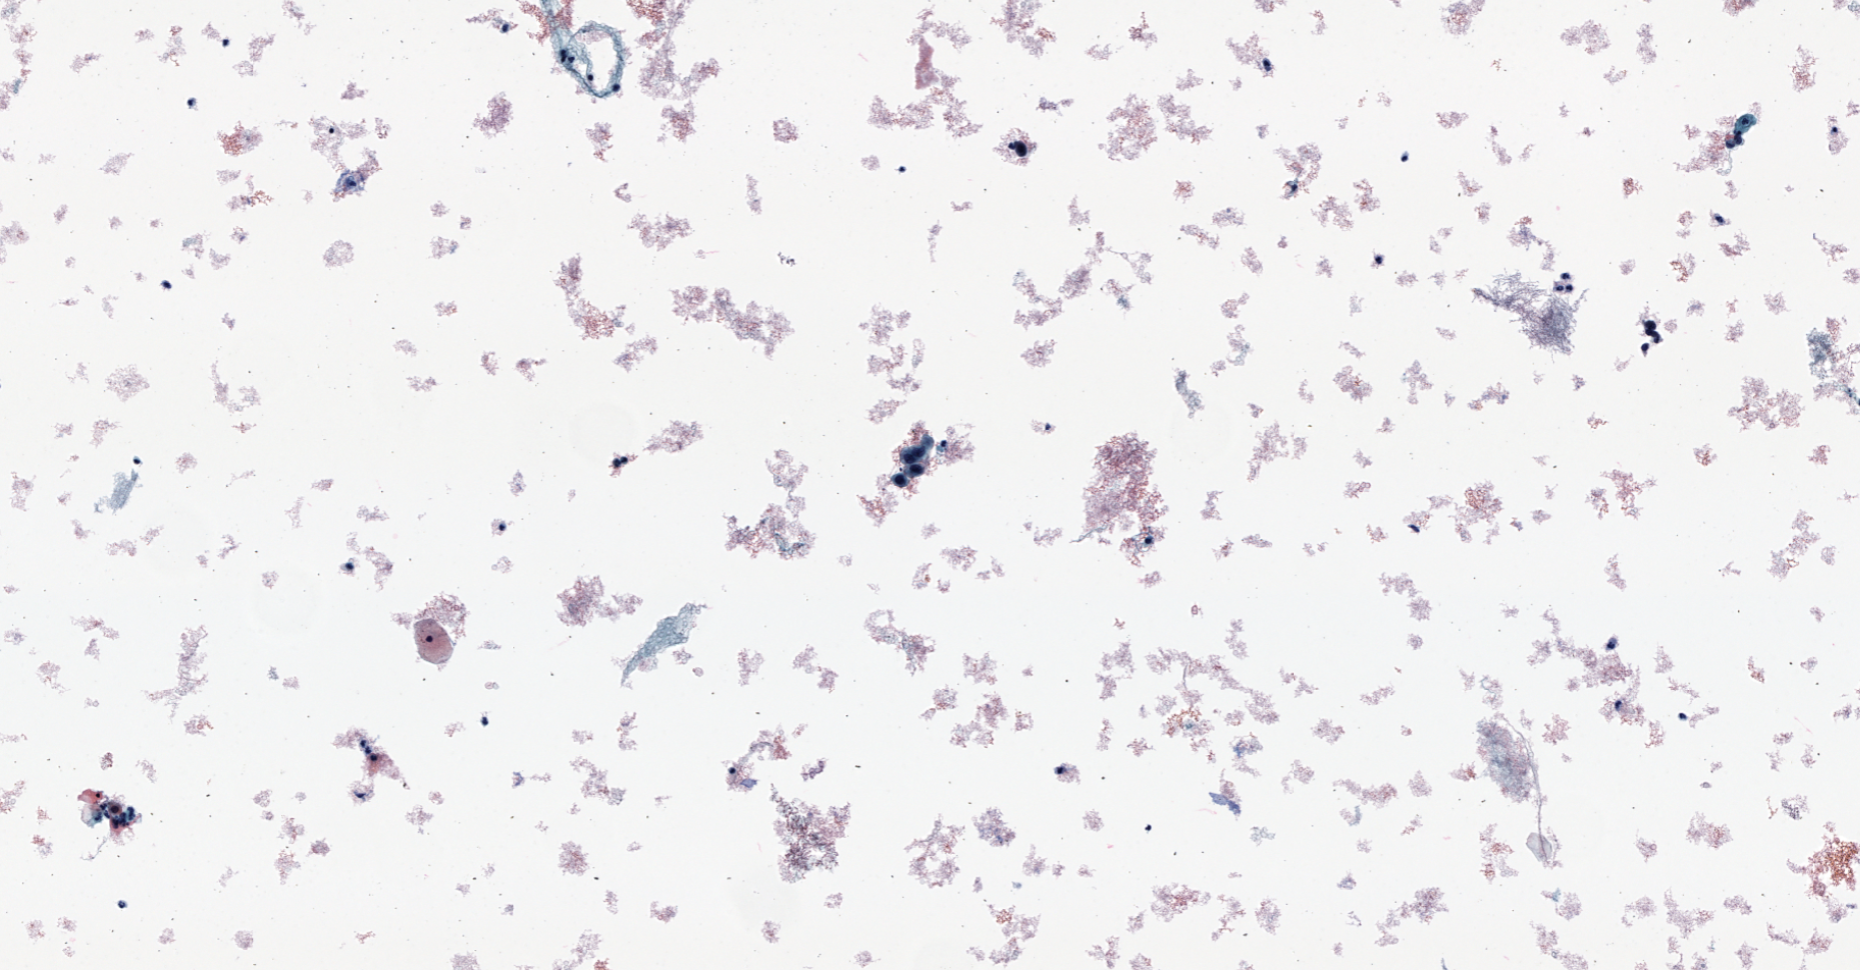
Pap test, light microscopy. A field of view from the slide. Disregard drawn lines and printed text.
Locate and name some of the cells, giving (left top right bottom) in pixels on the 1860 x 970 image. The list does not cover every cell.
1. High-grade squamous intraepithelial lesion (HSIL): (851 414 989 540)
2. Atypical squamous cells, cannot exclude HSIL (ASC-H): (976 110 1070 183)
3. Atypical squamous cells, cannot exclude HSIL (ASC-H): (1612 287 1696 374)